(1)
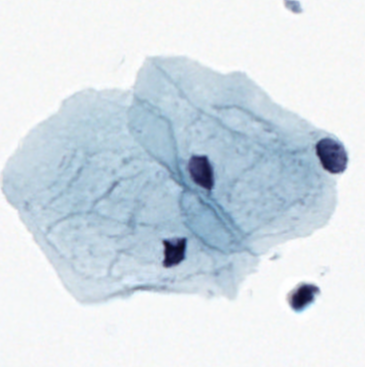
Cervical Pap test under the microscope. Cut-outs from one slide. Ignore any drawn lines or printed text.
Finding: superficial squamous cell(s)
Category: normal cellular component
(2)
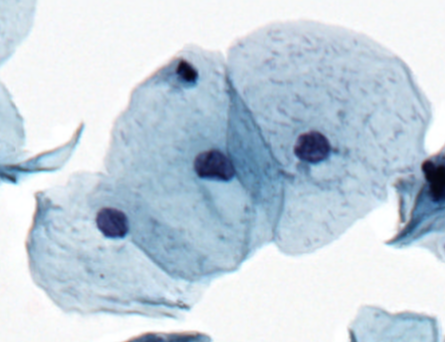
Finding: intermediate squamous cell(s)
Category: normal cellular component
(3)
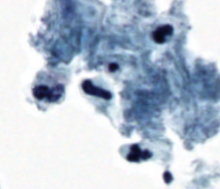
Finding: neutrophil(s)
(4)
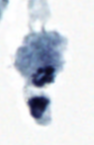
Finding: neutrophil(s)
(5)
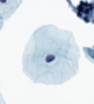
Finding: superficial squamous cell(s)
Category: normal cellular component
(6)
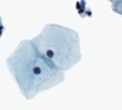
Finding: intermediate squamous cell(s)
Category: normal cellular component
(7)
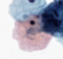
Finding: superficial squamous cell(s)
Category: normal cellular component
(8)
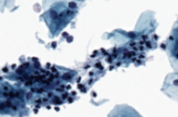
Finding: neutrophil(s)